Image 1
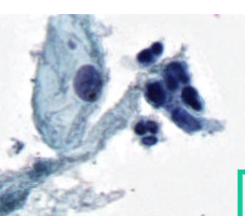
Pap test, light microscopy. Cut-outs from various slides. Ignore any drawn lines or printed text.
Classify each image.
Intermediate squamous cell(s). Category: normal cellular component.
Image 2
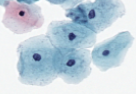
This shows intermediate squamous cell(s).